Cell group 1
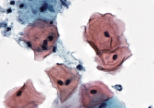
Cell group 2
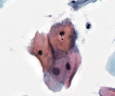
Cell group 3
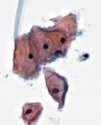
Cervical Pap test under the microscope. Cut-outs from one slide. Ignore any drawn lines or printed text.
Cell group 1: superficial squamous cell(s)
Cell group 2: superficial squamous cell(s)
Cell group 3: superficial squamous cell(s)